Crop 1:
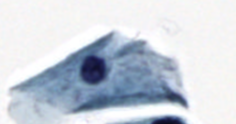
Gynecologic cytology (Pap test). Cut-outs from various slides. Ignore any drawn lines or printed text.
This shows intermediate squamous cell(s).
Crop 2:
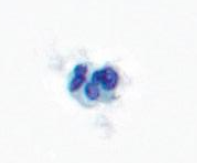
The finding here is polymorphonuclear neutrophil(s).
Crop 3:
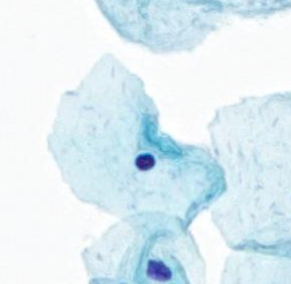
This shows superficial squamous cell(s).
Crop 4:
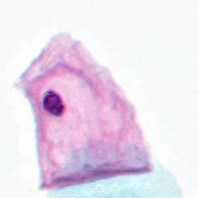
Superficial squamous cell(s). Category: normal cellular component.
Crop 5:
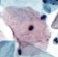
This shows superficial squamous cell(s).
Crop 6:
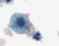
Parabasal cell(s). Category: normal cellular component.